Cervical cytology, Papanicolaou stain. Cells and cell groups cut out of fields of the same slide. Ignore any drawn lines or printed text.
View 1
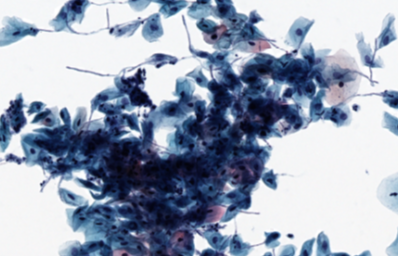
Candida spp.
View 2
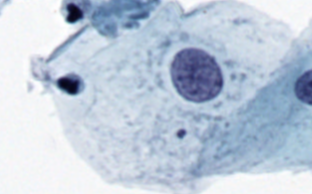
Seen here: intermediate squamous cell(s) (category: normal cellular component).